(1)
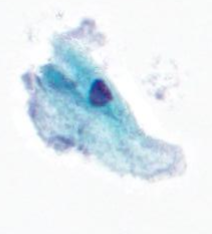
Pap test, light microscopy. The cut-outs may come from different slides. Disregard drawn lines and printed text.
{"finding": "Gardnerella vaginalis", "category": "organism"}
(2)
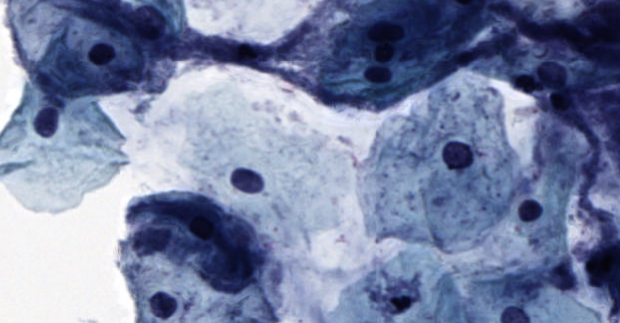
{"finding": "intermediate squamous cell(s)", "category": "normal cellular component"}
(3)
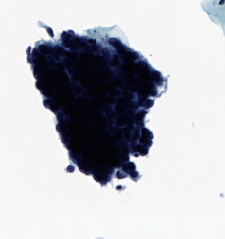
{"finding": "ASC-H", "category": "epithelial cell abnormality, squamous"}
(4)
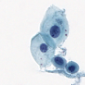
{"finding": "intermediate squamous cell(s)", "category": "normal cellular component"}
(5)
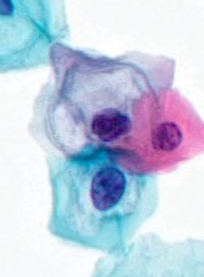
{"finding": "LSIL", "category": "epithelial cell abnormality, squamous"}